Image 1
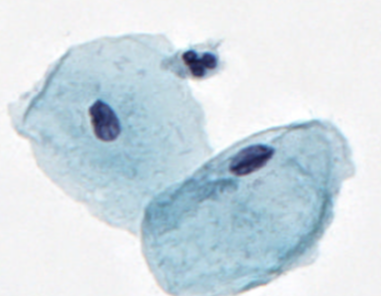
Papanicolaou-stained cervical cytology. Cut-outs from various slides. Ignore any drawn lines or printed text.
This shows intermediate squamous cell(s).
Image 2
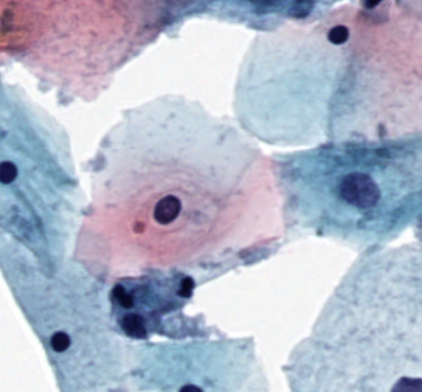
Read as shift in flora suggestive of bacterial vaginosis.
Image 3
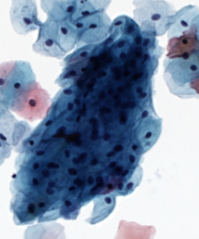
Read as atypical squamous cells of undetermined significance (ASC-US).
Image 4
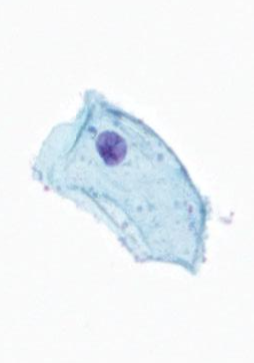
This shows intermediate squamous cell(s).